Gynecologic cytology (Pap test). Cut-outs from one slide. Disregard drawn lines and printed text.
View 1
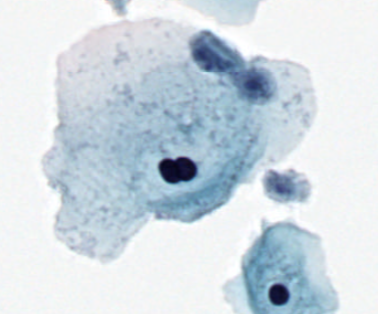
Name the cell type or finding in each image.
This shows intermediate squamous cell(s).
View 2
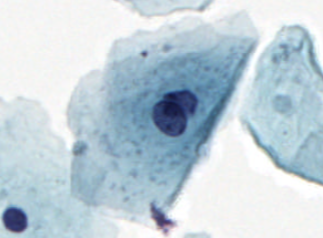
This shows intermediate squamous cell(s).
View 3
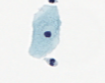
Superficial squamous cell(s). Category: normal cellular component.
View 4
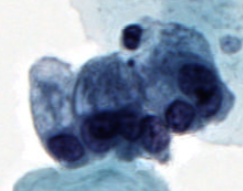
Seen here: endocervical cell(s) (category: normal cellular component).